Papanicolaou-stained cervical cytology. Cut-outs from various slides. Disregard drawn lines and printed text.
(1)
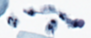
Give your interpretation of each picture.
The finding here is polymorphonuclear neutrophil(s).
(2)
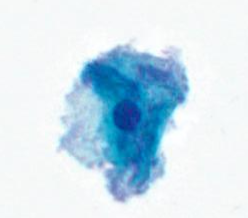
Gardnerella vaginalis.
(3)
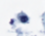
Seen here: parabasal cell(s) (category: normal cellular component).